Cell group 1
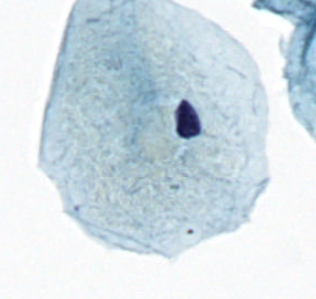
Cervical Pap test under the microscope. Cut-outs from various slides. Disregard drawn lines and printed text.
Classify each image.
Interpretation: intermediate squamous cell(s).
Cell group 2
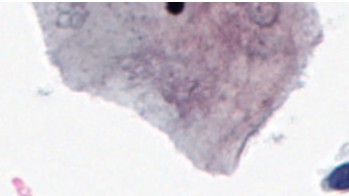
Seen here: superficial squamous cell(s) (category: normal cellular component).
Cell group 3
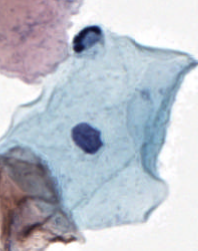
Seen here: intermediate squamous cell(s) (category: normal cellular component).